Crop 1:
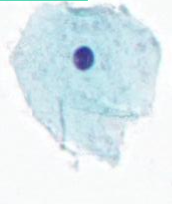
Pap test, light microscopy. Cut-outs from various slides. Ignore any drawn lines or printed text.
Finding: intermediate squamous cell(s)
Category: normal cellular component
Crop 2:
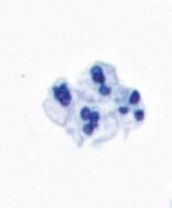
Finding: neutrophil(s)
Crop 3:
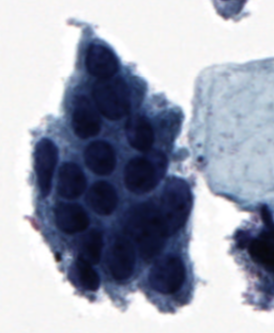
Finding: endocervical glandular cell(s)
Category: normal cellular component
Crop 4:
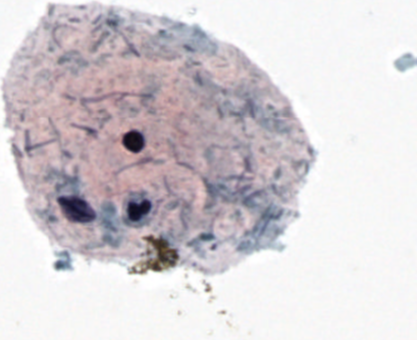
Finding: superficial squamous cell(s)
Category: normal cellular component
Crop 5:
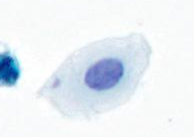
Finding: squamous metaplasia
Category: non-neoplastic finding
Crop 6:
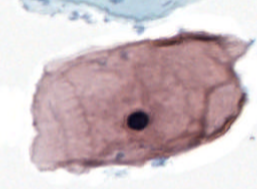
Finding: superficial squamous cell(s)
Category: normal cellular component